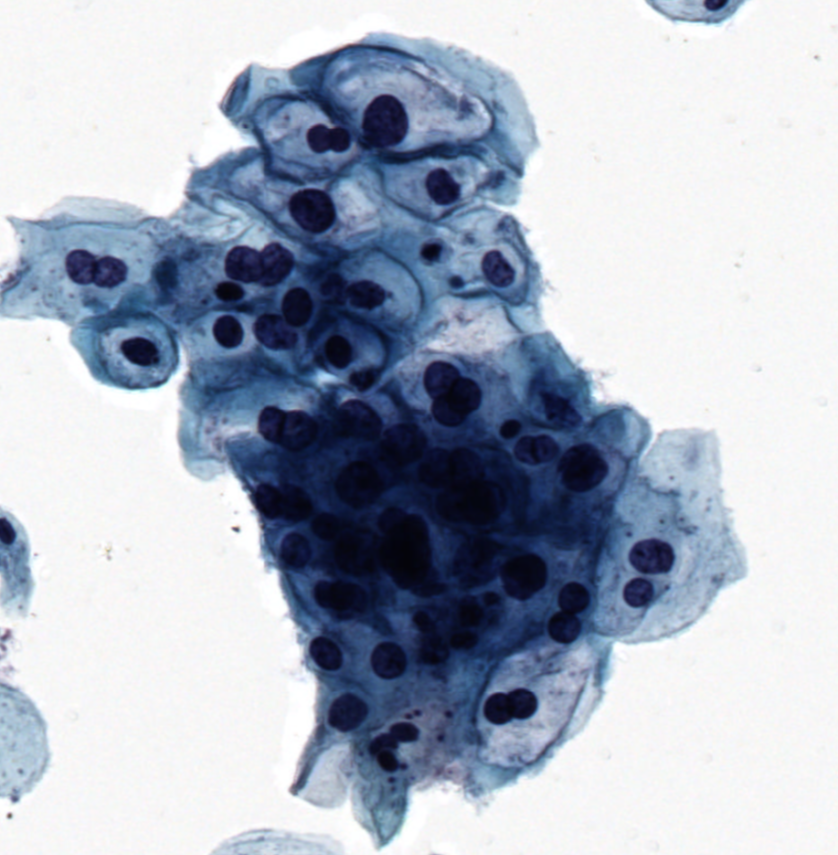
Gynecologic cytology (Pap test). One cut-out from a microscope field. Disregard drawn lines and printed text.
LSIL.